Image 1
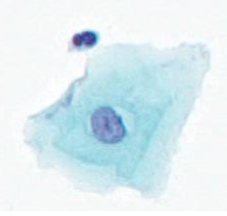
Pap test, light microscopy.
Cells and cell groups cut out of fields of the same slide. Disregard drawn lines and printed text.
This shows intermediate squamous cell(s).
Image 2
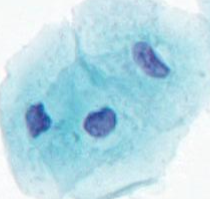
Seen here: intermediate squamous cell(s) (category: normal cellular component).
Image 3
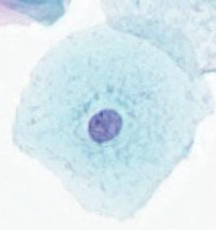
Squamous cell(s) with a perinuclear halo.